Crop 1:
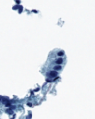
Papanicolaou-stained cervical cytology.
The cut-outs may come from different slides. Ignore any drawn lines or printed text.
Finding: endocervical cell(s)
Category: normal cellular component
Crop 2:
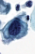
Finding: HSIL
Category: epithelial cell abnormality, squamous
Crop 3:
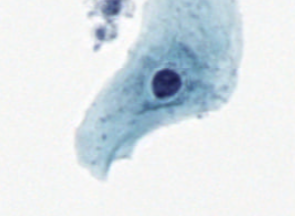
Finding: intermediate squamous cell(s)
Category: normal cellular component
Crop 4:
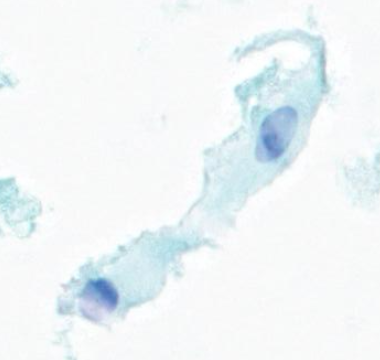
Finding: squamous metaplasia
Category: non-neoplastic finding
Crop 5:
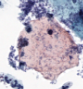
Finding: superficial squamous cell(s)
Category: normal cellular component
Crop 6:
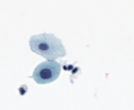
Finding: ASC-US
Category: epithelial cell abnormality, squamous
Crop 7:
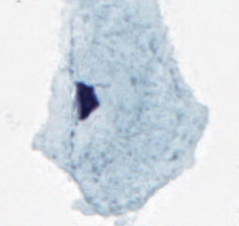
Finding: superficial squamous cell(s)
Category: normal cellular component
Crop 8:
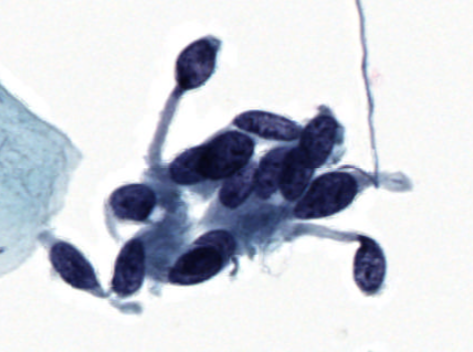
Finding: adenocarcinoma, not otherwise specified
Category: epithelial cell abnormality, glandular